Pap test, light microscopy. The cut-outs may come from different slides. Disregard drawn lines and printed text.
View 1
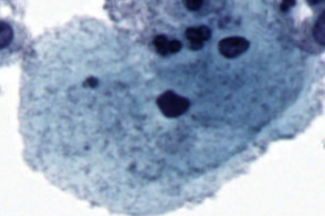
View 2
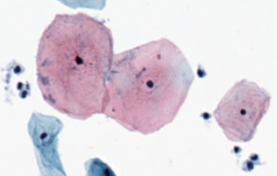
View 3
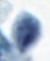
View 1: superficial squamous cell(s)
View 2: superficial squamous cell(s)
View 3: Trichomonas vaginalis